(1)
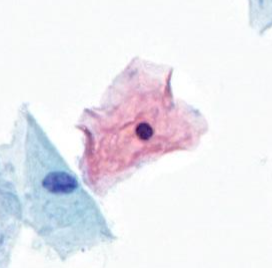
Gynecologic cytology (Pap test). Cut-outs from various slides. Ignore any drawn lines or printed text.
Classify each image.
Superficial squamous cell(s).
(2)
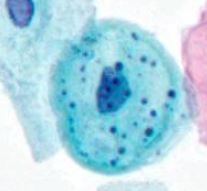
Keratotic change. Category: non-neoplastic finding.
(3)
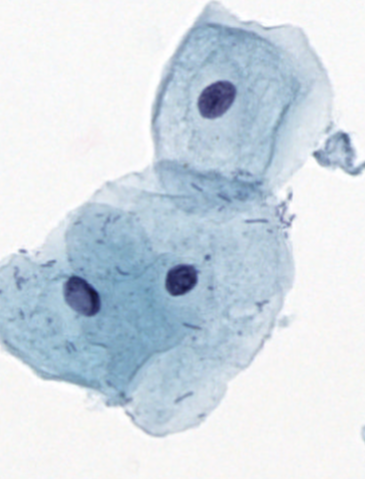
Intermediate squamous cell(s). Category: normal cellular component.
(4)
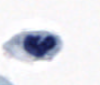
Interpretation: neutrophil(s).
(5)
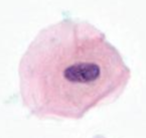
Read as keratotic change.
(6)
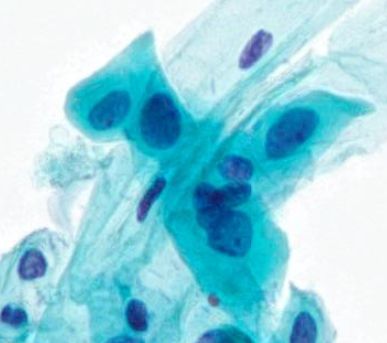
This shows LSIL.
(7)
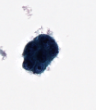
Atypical glandular cells, NOS.
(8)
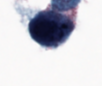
Seen here: cell(s) infected with herpes simplex virus (HSV) (category: organism).